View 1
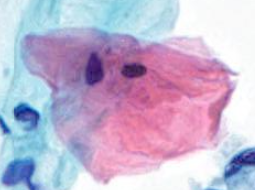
Pap test, light microscopy.
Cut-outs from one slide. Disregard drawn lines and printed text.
Superficial squamous cell(s). Category: normal cellular component.
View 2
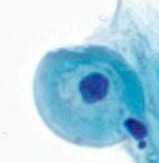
This shows squamous metaplasia.
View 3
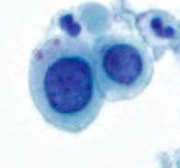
The finding here is HSIL.
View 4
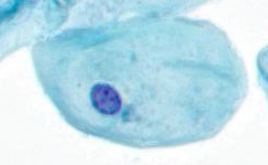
Intermediate squamous cell(s). Category: normal cellular component.